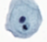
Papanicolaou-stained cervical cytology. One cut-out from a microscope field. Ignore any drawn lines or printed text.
Intermediate squamous cell(s). Category: normal cellular component.